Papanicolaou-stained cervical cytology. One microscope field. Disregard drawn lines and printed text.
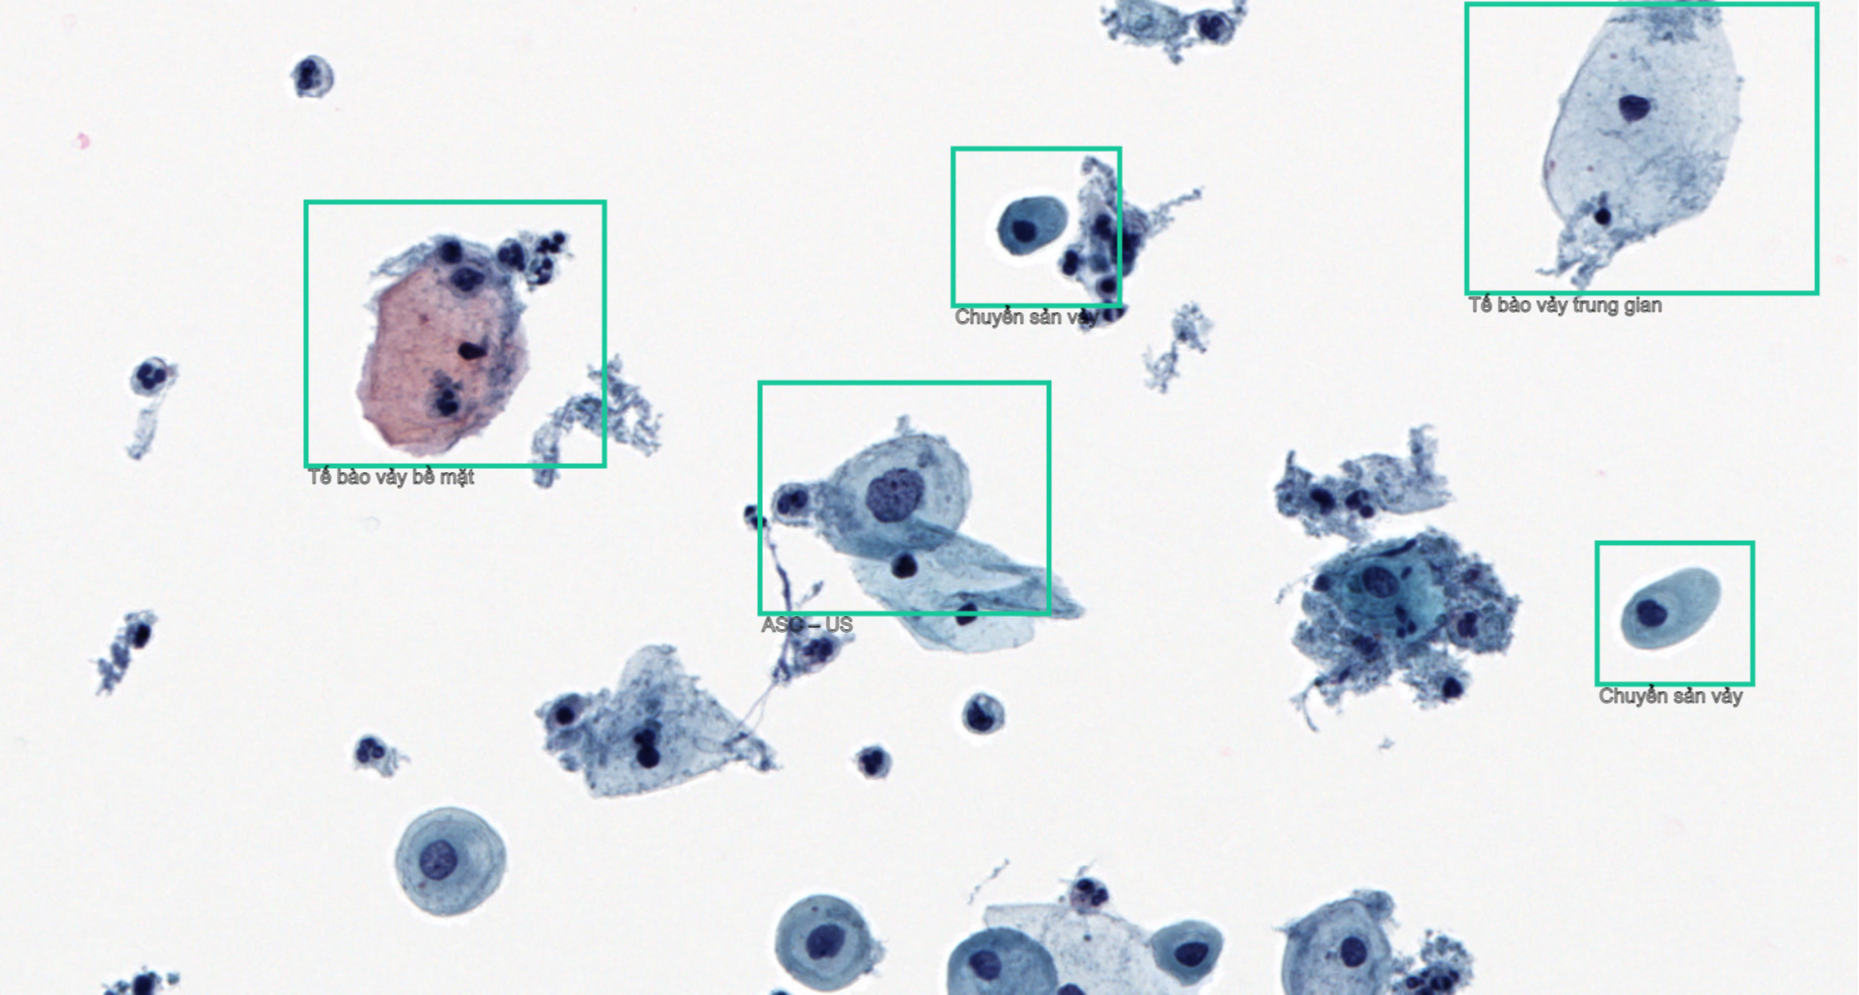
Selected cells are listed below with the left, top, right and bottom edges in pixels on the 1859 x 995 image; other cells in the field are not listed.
- left=307, top=203, right=605, bottom=466: superficial squamous cell(s)
- left=343, top=788, right=528, bottom=968: squamous metaplasia
- left=761, top=383, right=1050, bottom=614: atypical squamous cells of undetermined significance (ASC-US)
- left=954, top=149, right=1120, bottom=306: squamous metaplasia
- left=1467, top=5, right=1818, bottom=294: intermediate squamous cell(s)
- left=1598, top=543, right=1753, bottom=685: squamous metaplasia